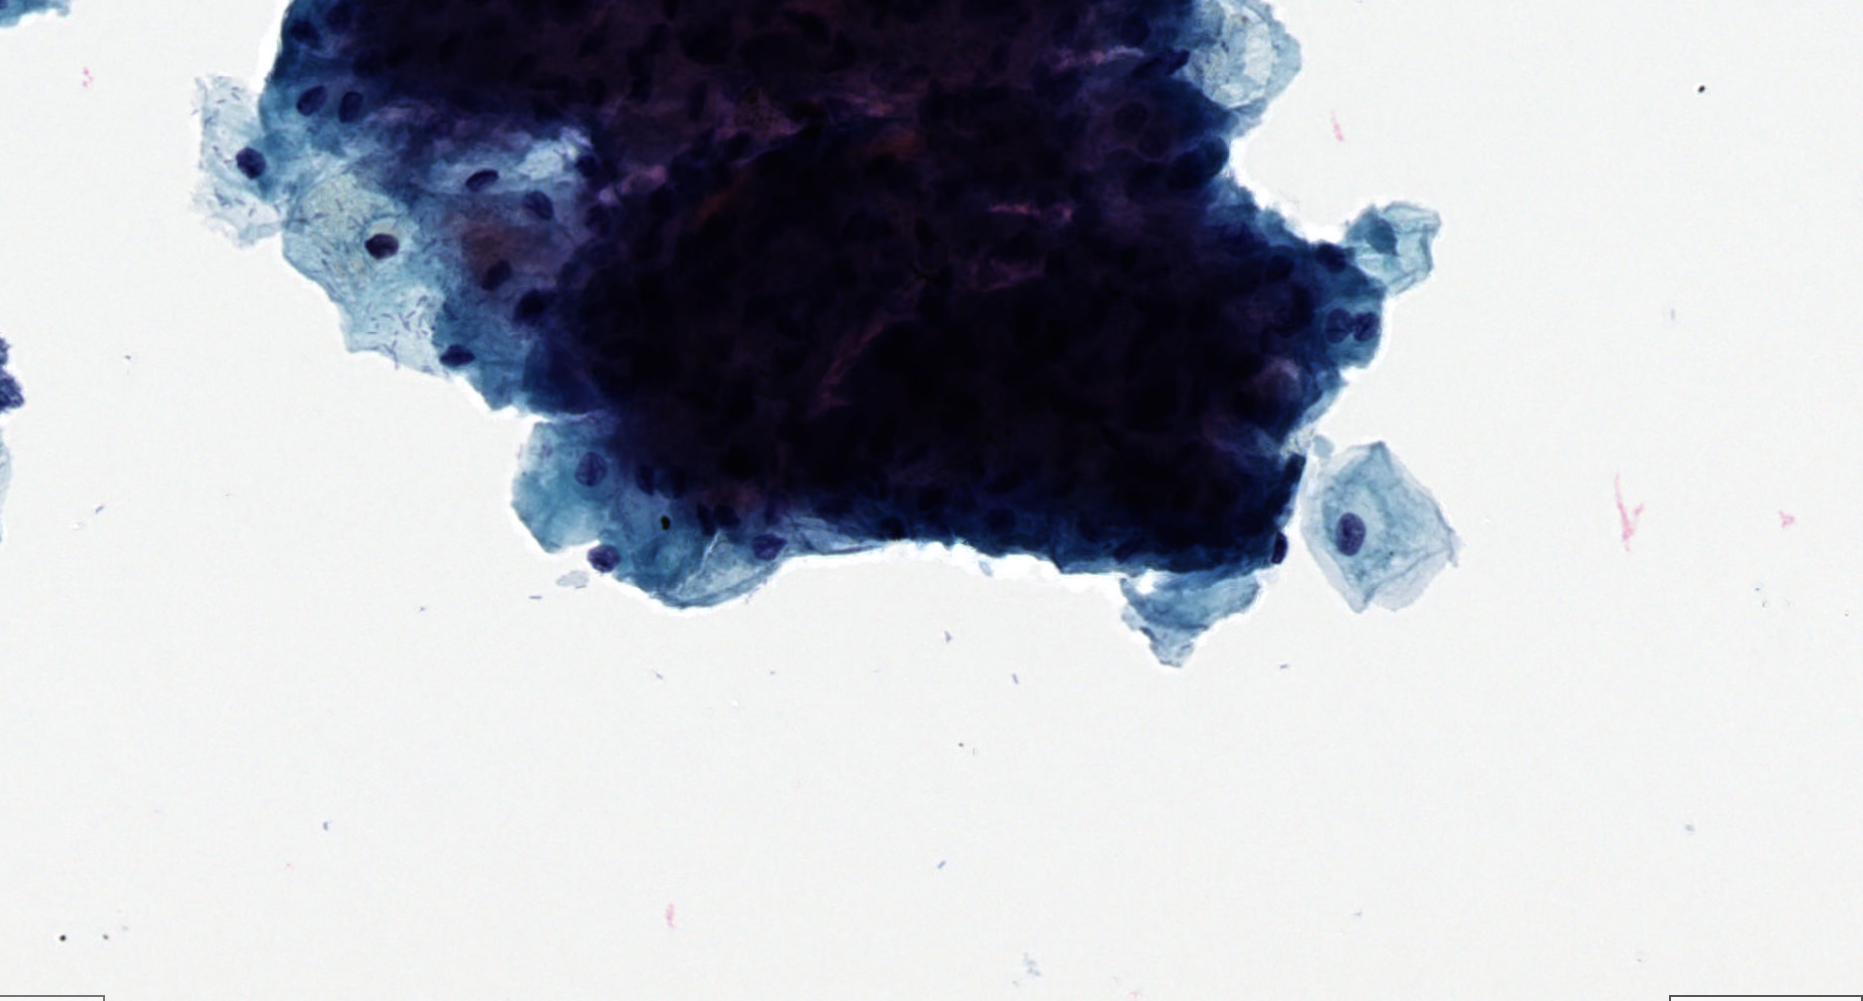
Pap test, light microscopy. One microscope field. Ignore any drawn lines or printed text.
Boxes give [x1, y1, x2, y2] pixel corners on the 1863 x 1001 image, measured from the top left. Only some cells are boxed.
- [1269, 416, 1477, 644]: intermediate squamous cell(s)